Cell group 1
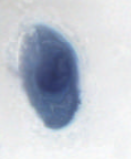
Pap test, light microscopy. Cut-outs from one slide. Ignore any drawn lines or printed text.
The finding here is parabasal cell(s).
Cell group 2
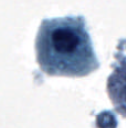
Seen here: parabasal cell(s) (category: normal cellular component).